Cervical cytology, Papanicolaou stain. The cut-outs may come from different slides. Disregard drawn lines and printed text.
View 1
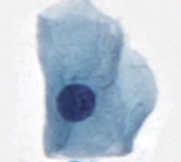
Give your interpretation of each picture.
Intermediate squamous cell(s). Category: normal cellular component.
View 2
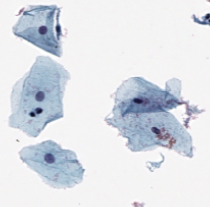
Interpretation: intermediate squamous cell(s).
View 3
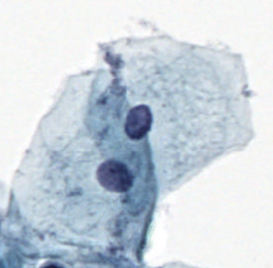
Intermediate squamous cell(s).